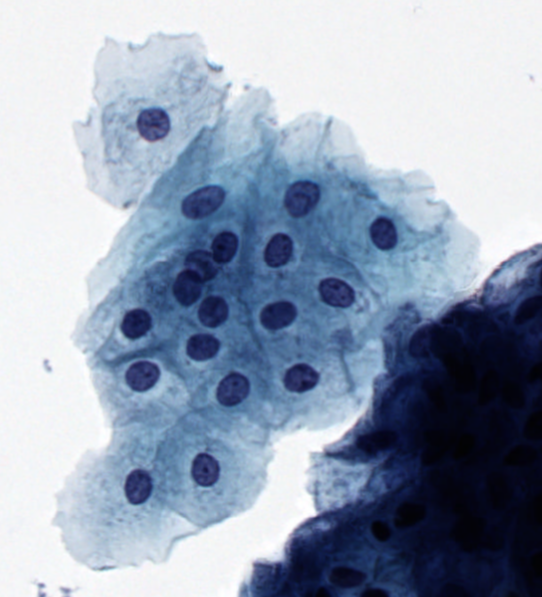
Gynecologic cytology (Pap test).
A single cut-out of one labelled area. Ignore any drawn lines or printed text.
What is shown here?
This shows intermediate squamous cell(s).